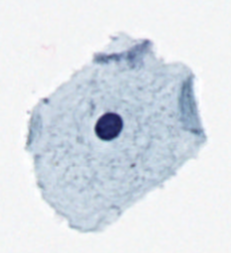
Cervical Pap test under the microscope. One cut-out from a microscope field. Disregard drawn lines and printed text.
Superficial squamous cell(s).